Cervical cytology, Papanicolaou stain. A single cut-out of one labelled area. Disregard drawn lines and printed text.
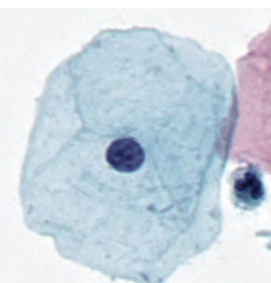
This shows intermediate squamous cell(s).